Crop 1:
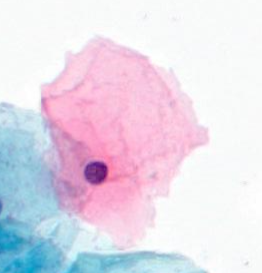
Cervical Pap test under the microscope.
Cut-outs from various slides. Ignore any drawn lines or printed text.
Superficial squamous cell(s).
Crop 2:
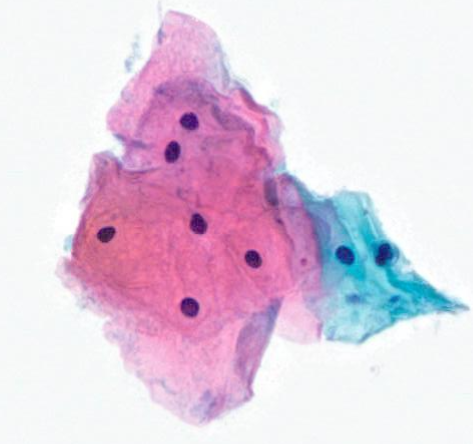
The finding here is superficial squamous cell(s).
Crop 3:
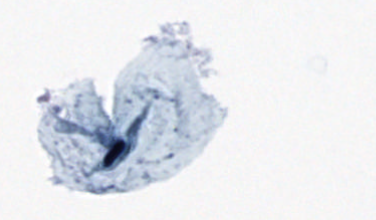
Superficial squamous cell(s). Category: normal cellular component.
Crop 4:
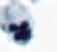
Interpretation: neutrophil(s).